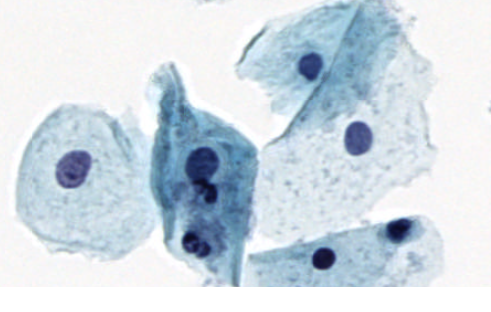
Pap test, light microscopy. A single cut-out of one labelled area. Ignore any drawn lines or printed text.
This shows intermediate squamous cell(s).